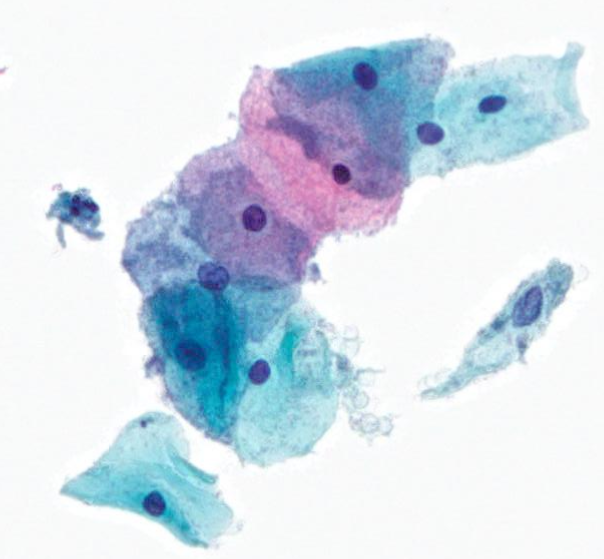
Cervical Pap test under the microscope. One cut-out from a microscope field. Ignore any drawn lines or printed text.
{"finding": "intermediate squamous cell(s)", "category": "normal cellular component"}